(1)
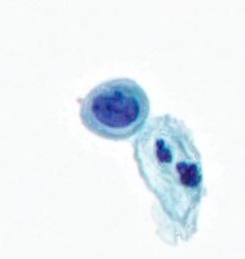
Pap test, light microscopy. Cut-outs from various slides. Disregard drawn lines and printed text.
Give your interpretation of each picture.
Atypical squamous cells, cannot exclude HSIL (ASC-H).
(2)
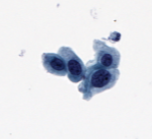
The finding here is atypical squamous cells, cannot exclude HSIL (ASC-H).
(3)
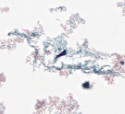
Seen here: fungal organisms morphologically consistent with Candida spp. (category: organism).
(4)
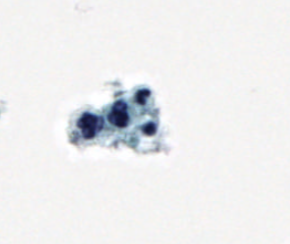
This shows polymorphonuclear neutrophil(s).
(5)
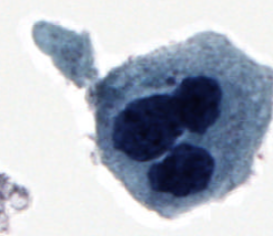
Seen here: HSIL (category: epithelial cell abnormality, squamous).
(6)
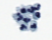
Polymorphonuclear neutrophil(s).